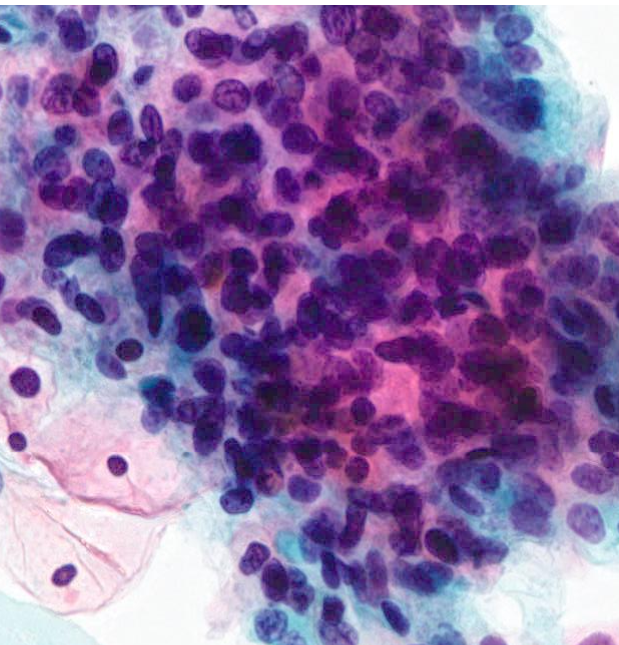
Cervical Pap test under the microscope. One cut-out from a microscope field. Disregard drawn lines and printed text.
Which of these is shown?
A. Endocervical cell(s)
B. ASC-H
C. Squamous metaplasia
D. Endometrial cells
B. ASC-H